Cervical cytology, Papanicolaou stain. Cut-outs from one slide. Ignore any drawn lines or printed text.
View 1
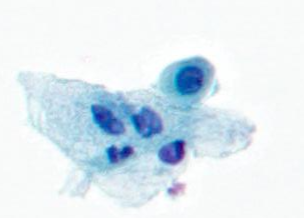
{"finding": "squamous metaplasia", "category": "non-neoplastic finding"}
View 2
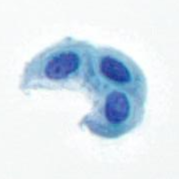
{"finding": "squamous metaplasia", "category": "non-neoplastic finding"}
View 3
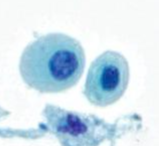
{"finding": "parabasal cell(s)", "category": "normal cellular component"}
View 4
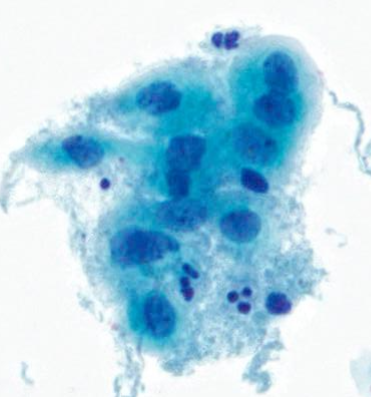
{"finding": "squamous metaplasia", "category": "non-neoplastic finding"}
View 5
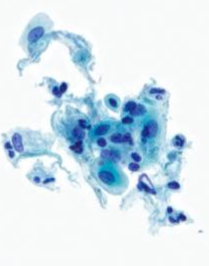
{"finding": "squamous metaplasia", "category": "non-neoplastic finding"}